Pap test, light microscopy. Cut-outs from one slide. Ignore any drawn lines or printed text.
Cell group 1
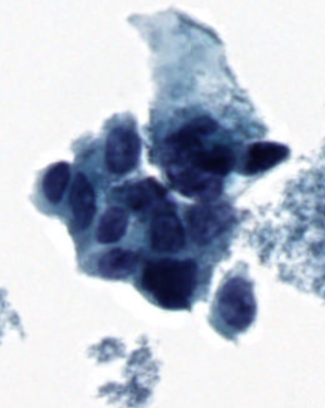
Finding: HSIL
Category: epithelial cell abnormality, squamous
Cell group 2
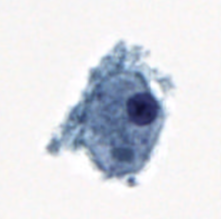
Finding: intermediate squamous cell(s)
Category: normal cellular component
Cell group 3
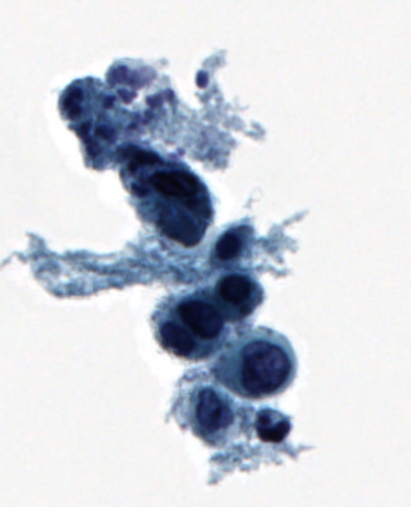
Finding: HSIL
Category: epithelial cell abnormality, squamous
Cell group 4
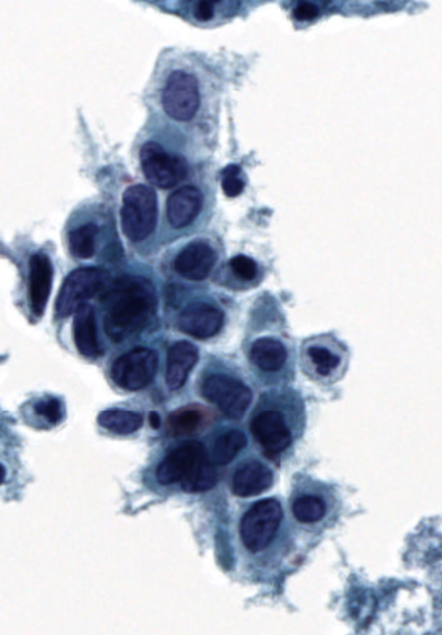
Finding: HSIL
Category: epithelial cell abnormality, squamous
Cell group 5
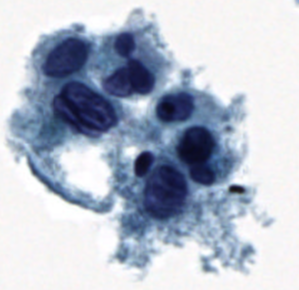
Finding: HSIL
Category: epithelial cell abnormality, squamous